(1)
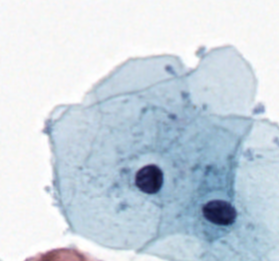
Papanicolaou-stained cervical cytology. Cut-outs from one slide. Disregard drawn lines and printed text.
Intermediate squamous cell(s). Category: normal cellular component.
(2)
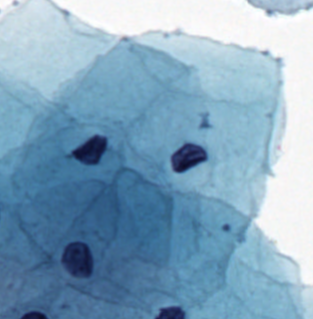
Intermediate squamous cell(s).
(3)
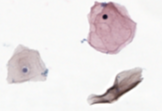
Read as superficial squamous cell(s).
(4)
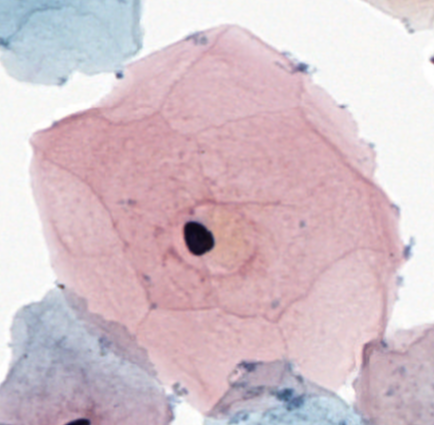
Seen here: superficial squamous cell(s) (category: normal cellular component).